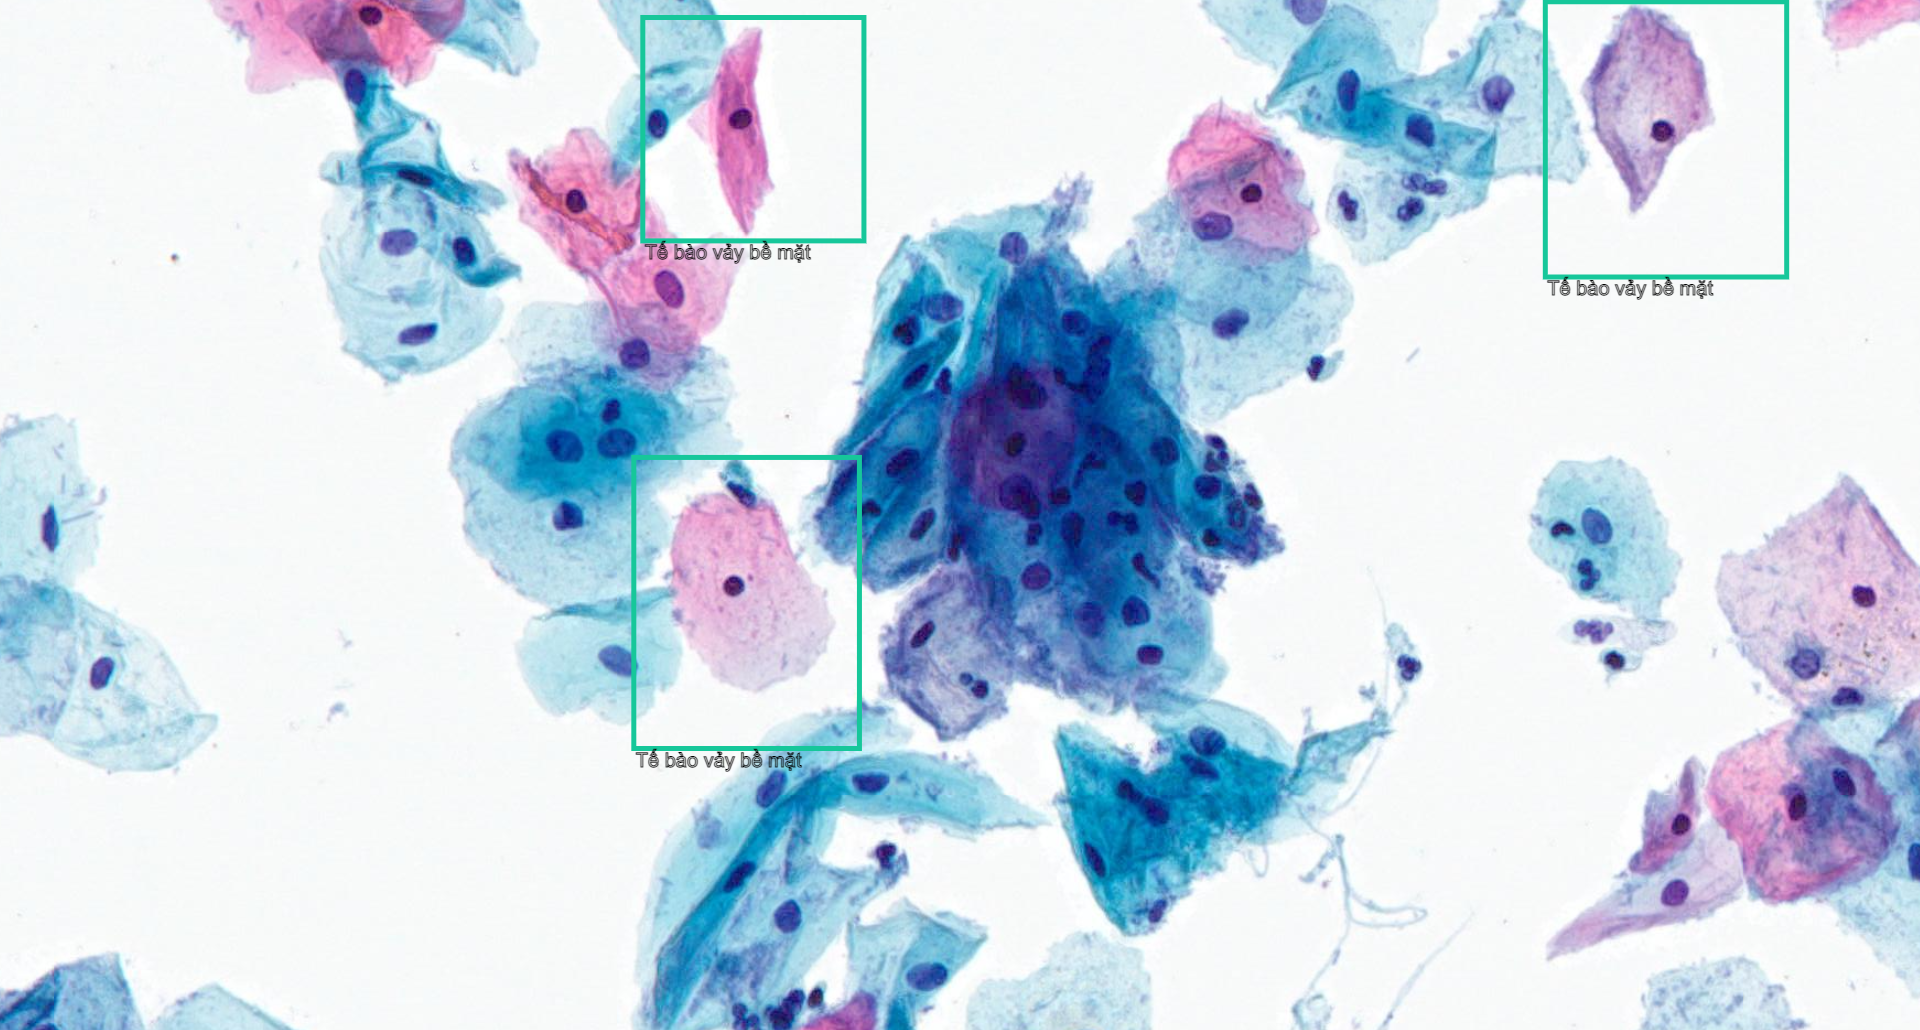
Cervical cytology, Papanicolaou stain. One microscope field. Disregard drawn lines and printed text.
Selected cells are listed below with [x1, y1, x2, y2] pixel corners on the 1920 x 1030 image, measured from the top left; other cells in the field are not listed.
Superficial squamous cell(s) at [634, 457, 859, 749]
Superficial squamous cell(s) at [643, 18, 864, 241]
Superficial squamous cell(s) at [659, 499, 841, 692]
Superficial squamous cell(s) at [665, 51, 823, 232]
Superficial squamous cell(s) at [1545, 2, 1787, 277]
Gardnerella vaginalis (shift in flora suggestive of bacterial vaginosis) at [1576, 14, 1748, 204]
Gardnerella vaginalis (shift in flora suggestive of bacterial vaginosis) at [1694, 728, 1894, 905]
Gardnerella vaginalis (shift in flora suggestive of bacterial vaginosis) at [1722, 496, 1915, 684]